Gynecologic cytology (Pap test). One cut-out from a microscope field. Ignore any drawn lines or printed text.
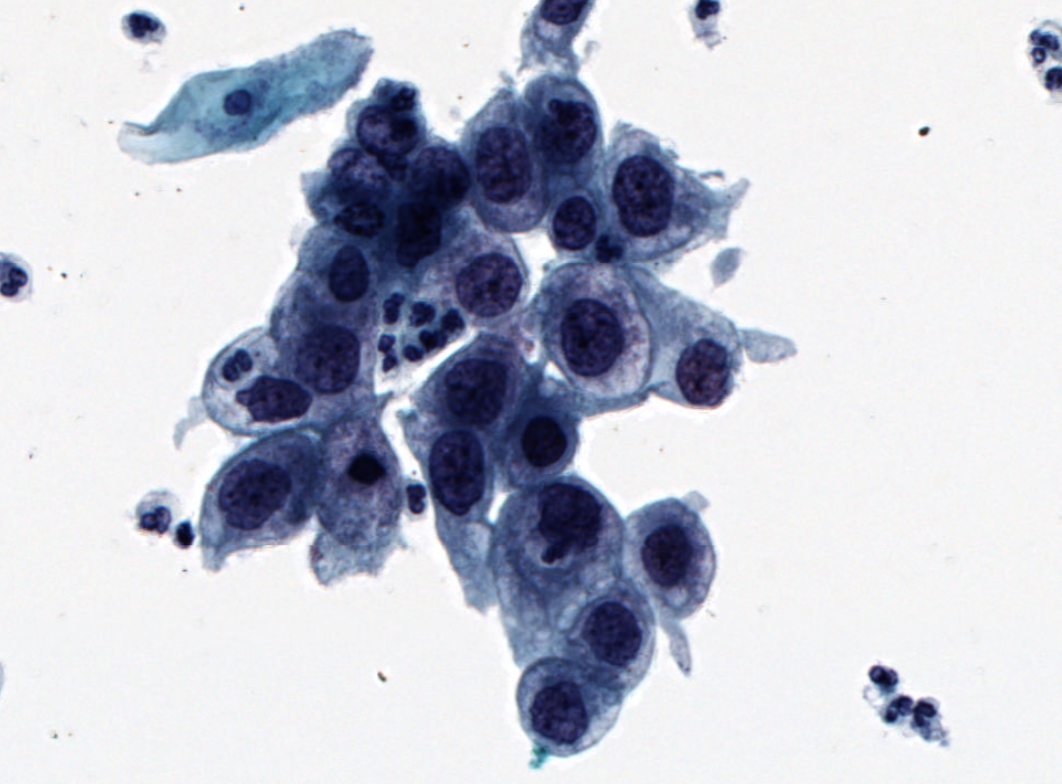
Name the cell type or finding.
Read as high-grade squamous intraepithelial lesion (HSIL).